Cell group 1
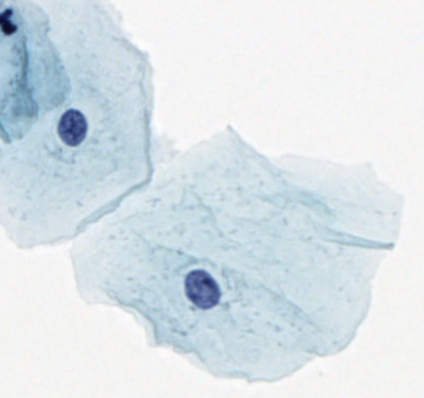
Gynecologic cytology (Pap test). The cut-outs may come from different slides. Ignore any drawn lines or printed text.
Superficial squamous cell(s).
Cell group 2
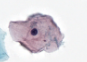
Superficial squamous cell(s).
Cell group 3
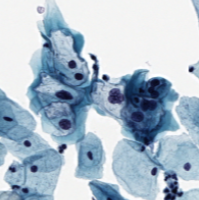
Low-grade squamous intraepithelial lesion (LSIL). Category: epithelial cell abnormality, squamous.
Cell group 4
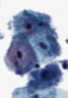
The finding here is Gardnerella vaginalis.
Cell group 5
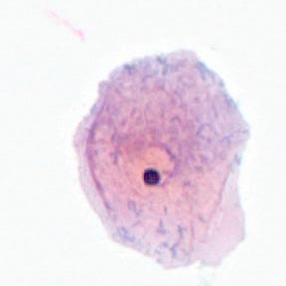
Seen here: superficial squamous cell(s) (category: normal cellular component).